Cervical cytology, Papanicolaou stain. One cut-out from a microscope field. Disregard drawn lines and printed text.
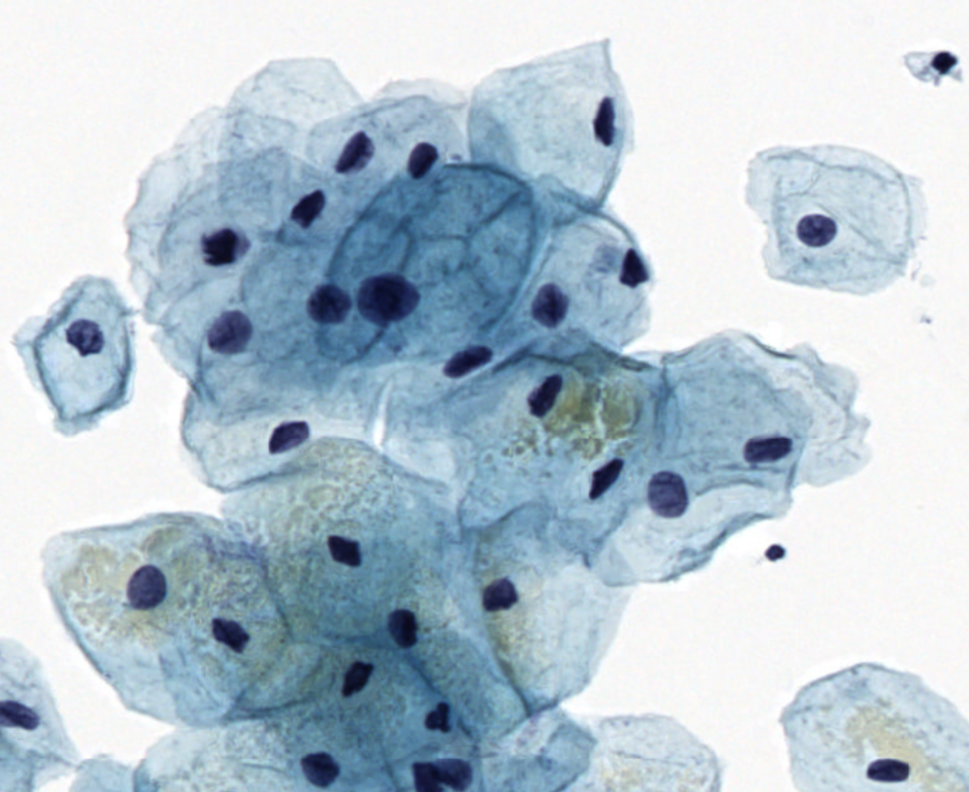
The finding here is superficial squamous cell(s).